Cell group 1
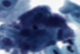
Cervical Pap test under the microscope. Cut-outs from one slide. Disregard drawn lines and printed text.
This shows Gardnerella vaginalis.
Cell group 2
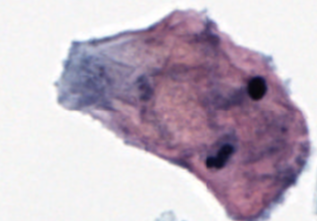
This shows superficial squamous cell(s).
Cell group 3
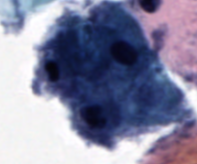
The finding here is Gardnerella vaginalis.
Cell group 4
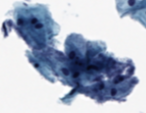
The finding here is Gardnerella vaginalis.
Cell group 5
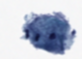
Gardnerella vaginalis.
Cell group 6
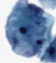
Seen here: Gardnerella vaginalis (category: organism).